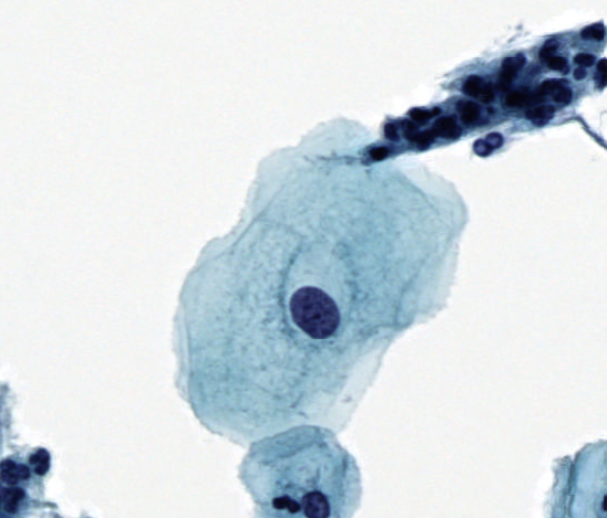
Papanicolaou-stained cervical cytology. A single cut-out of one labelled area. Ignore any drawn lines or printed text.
Intermediate squamous cell(s).